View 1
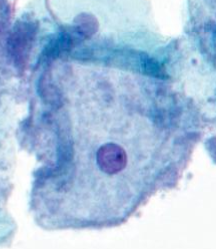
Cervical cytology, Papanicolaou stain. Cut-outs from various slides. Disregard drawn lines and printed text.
{"finding": "Gardnerella vaginalis", "category": "organism"}
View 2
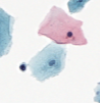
{"finding": "superficial squamous cell(s)", "category": "normal cellular component"}
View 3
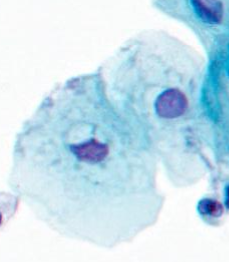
{"finding": "intermediate squamous cell(s)", "category": "normal cellular component"}
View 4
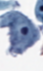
{"finding": "Gardnerella vaginalis", "category": "organism"}
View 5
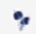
{"finding": "neutrophil(s)"}
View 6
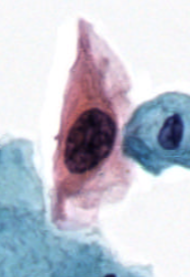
{"finding": "LSIL", "category": "epithelial cell abnormality, squamous"}